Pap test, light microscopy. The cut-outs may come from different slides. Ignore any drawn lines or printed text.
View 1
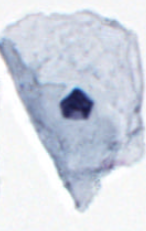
Seen here: intermediate squamous cell(s) (category: normal cellular component).
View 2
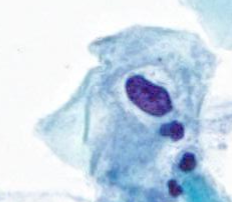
This shows low-grade squamous intraepithelial lesion (LSIL).
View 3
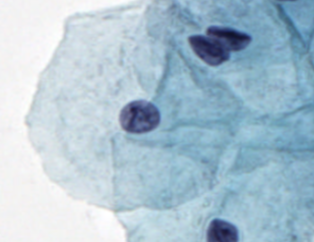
Intermediate squamous cell(s).
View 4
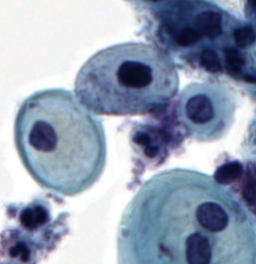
The finding here is parabasal cell(s).
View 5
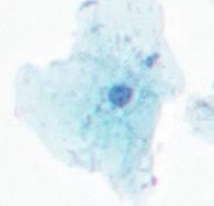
Superficial squamous cell(s).
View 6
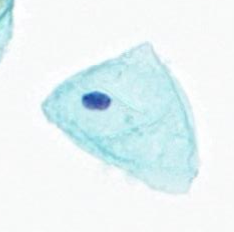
The finding here is intermediate squamous cell(s).